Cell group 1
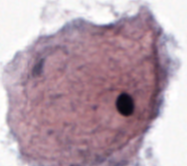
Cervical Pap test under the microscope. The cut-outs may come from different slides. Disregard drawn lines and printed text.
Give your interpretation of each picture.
Superficial squamous cell(s). Category: normal cellular component.
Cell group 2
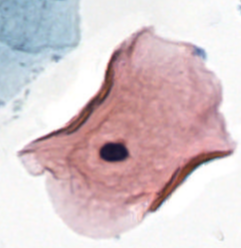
Seen here: superficial squamous cell(s) (category: normal cellular component).
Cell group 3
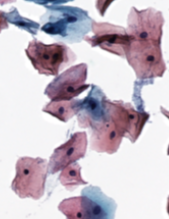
The finding here is superficial squamous cell(s).